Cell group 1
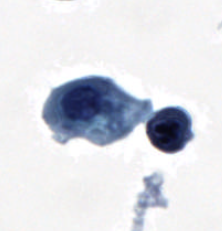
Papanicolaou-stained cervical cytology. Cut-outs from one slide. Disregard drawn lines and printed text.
Interpretation: parabasal cell(s).
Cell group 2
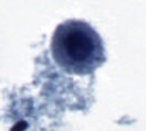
This shows parabasal cell(s).
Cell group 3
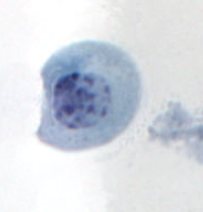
ASC-H.
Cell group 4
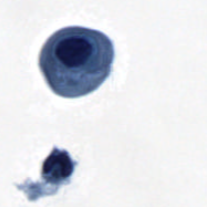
The finding here is parabasal cell(s).
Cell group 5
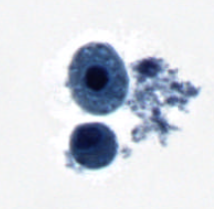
Read as parabasal cell(s).
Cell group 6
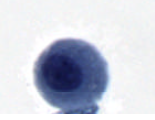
Read as parabasal cell(s).